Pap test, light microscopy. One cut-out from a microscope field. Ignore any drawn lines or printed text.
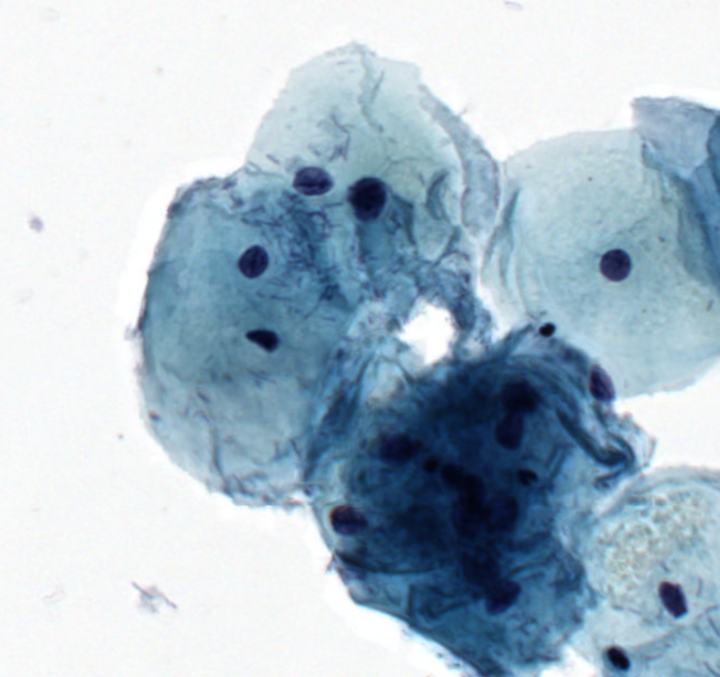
Read as intermediate squamous cell(s).